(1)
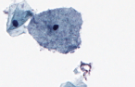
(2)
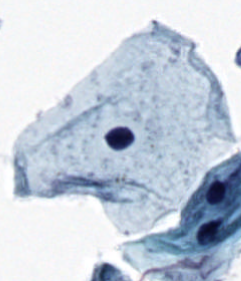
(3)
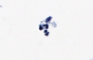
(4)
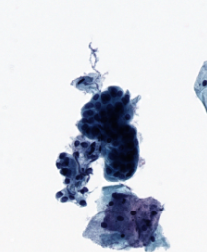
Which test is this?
Gynecologic cytology (Pap test).
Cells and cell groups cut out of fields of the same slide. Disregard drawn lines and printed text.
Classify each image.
Image 1: Gardnerella vaginalis
Image 2: intermediate squamous cell(s)
Image 3: neutrophil(s)
Image 4: endocervical glandular cell(s)